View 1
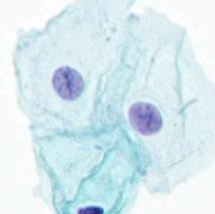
Cervical Pap test under the microscope.
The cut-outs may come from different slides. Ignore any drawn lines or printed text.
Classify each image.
This shows intermediate squamous cell(s).
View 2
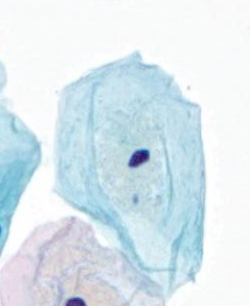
Seen here: superficial squamous cell(s) (category: normal cellular component).
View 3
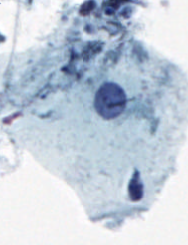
The finding here is intermediate squamous cell(s).
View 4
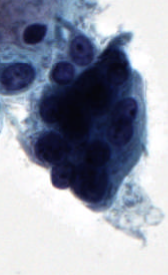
Interpretation: endocervical cell(s).
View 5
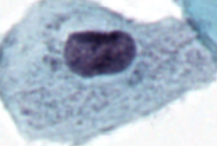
Read as low-grade squamous intraepithelial lesion (LSIL).
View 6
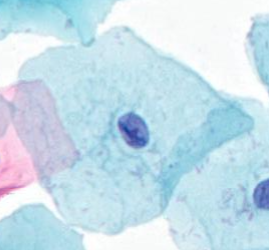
Intermediate squamous cell(s). Category: normal cellular component.
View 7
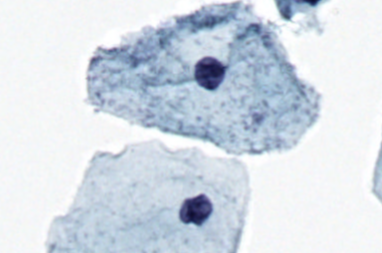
Intermediate squamous cell(s).
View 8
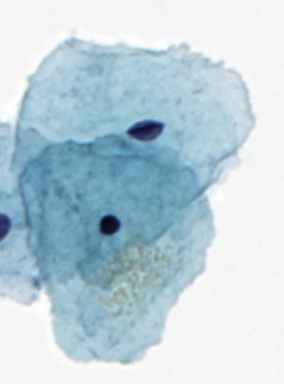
Superficial squamous cell(s).